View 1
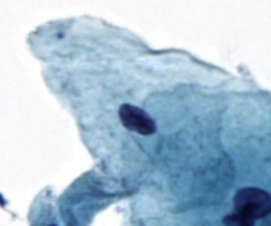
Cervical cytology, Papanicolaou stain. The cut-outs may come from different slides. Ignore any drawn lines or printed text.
The finding here is intermediate squamous cell(s).
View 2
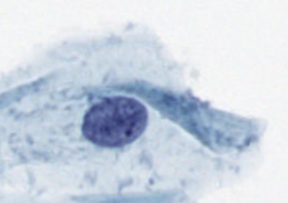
Intermediate squamous cell(s). Category: normal cellular component.
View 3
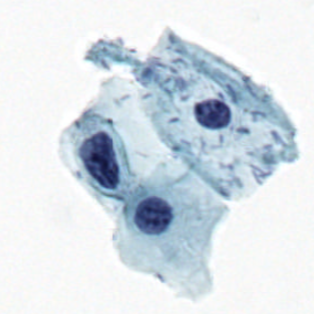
LSIL. Category: epithelial cell abnormality, squamous.
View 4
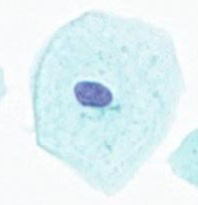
Intermediate squamous cell(s). Category: normal cellular component.
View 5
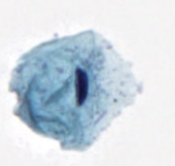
Intermediate squamous cell(s). Category: normal cellular component.
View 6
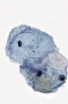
Intermediate squamous cell(s). Category: normal cellular component.